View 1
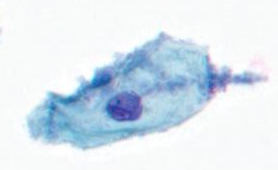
Cervical cytology, Papanicolaou stain.
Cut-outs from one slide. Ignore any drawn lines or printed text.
Gardnerella vaginalis (shift in flora suggestive of bacterial vaginosis). Category: organism.
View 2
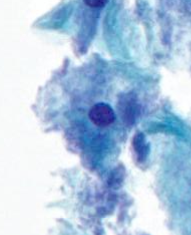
Gardnerella vaginalis (shift in flora suggestive of bacterial vaginosis). Category: organism.
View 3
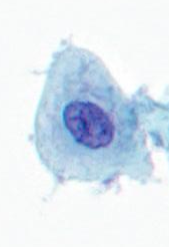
Squamous metaplasia. Category: non-neoplastic finding.
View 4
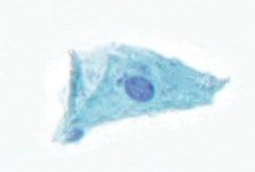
Intermediate squamous cell(s).
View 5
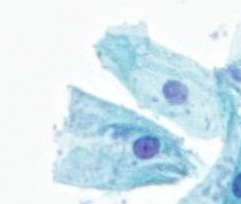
This shows intermediate squamous cell(s).
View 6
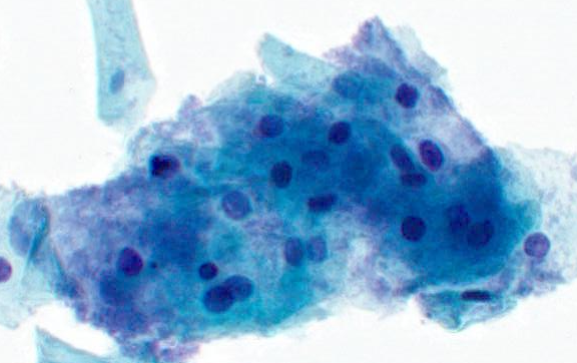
The finding here is Gardnerella vaginalis (shift in flora suggestive of bacterial vaginosis).
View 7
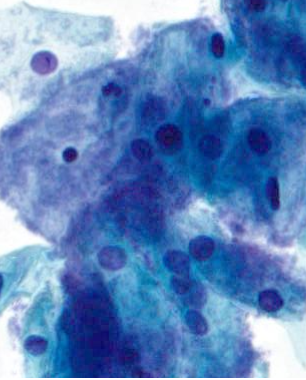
This shows Gardnerella vaginalis (shift in flora suggestive of bacterial vaginosis).
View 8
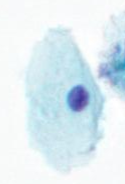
Interpretation: intermediate squamous cell(s).